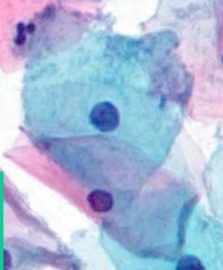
Gynecologic cytology (Pap test).
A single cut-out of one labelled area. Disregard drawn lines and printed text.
Intermediate squamous cell(s).